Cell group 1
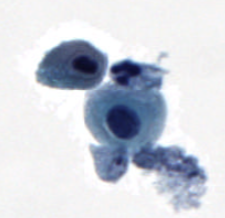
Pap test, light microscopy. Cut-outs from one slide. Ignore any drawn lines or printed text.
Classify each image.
This shows parabasal cell(s).
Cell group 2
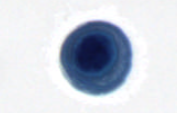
Seen here: parabasal cell(s) (category: normal cellular component).
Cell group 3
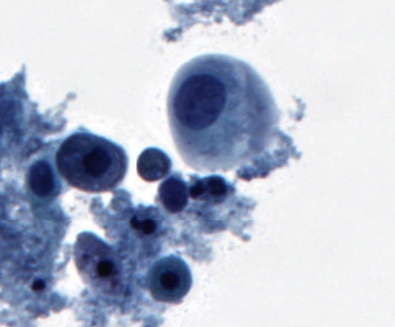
ASC-H. Category: epithelial cell abnormality, squamous.
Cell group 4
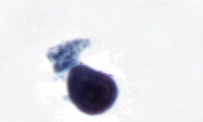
The finding here is basal cell(s).
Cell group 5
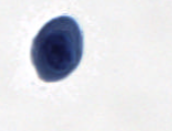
This shows parabasal cell(s).
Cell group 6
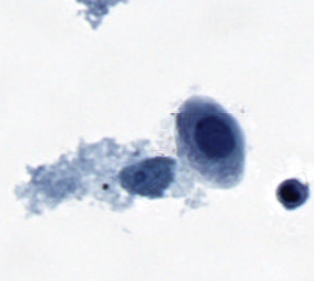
Read as parabasal cell(s).
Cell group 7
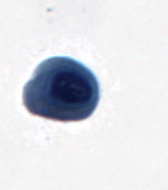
The finding here is parabasal cell(s).
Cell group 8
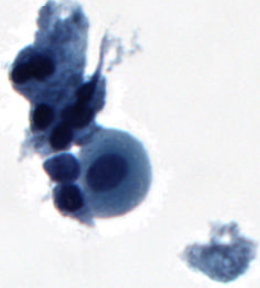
The finding here is parabasal cell(s).